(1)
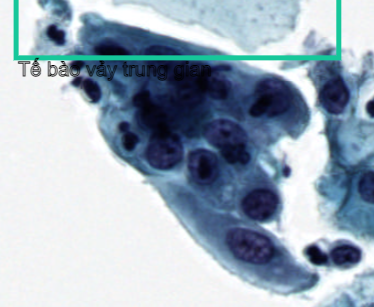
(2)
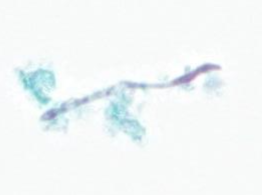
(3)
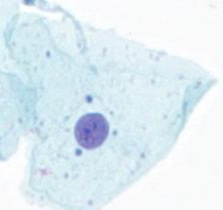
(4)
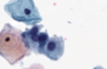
Cervical Pap test under the microscope.
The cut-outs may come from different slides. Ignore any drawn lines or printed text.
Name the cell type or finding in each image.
Image 1: squamous metaplasia
Image 2: Candida spp.
Image 3: intermediate squamous cell(s)
Image 4: squamous metaplasia